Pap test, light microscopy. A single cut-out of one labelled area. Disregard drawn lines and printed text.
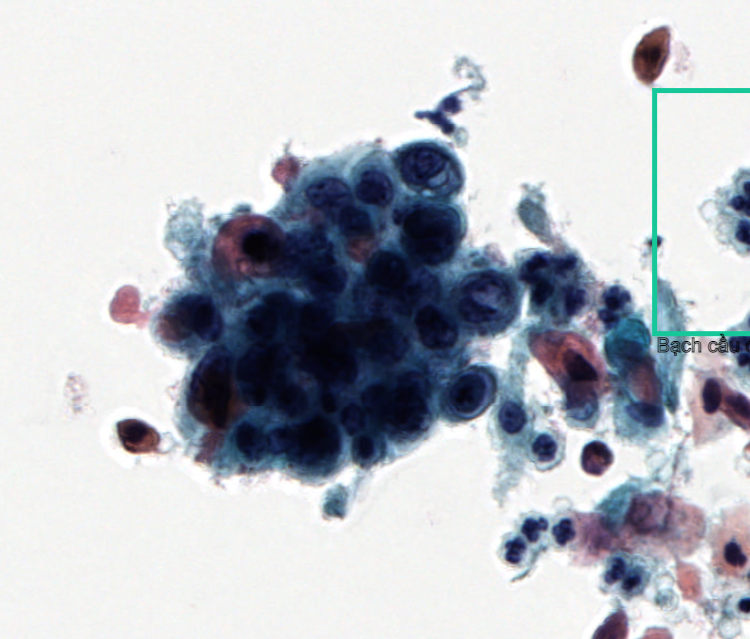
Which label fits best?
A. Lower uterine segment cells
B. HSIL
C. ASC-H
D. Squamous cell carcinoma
B. HSIL